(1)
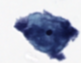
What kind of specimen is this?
Cervical Pap test under the microscope.
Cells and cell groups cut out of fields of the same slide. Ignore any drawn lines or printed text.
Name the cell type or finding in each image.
Read as shift in flora suggestive of bacterial vaginosis.
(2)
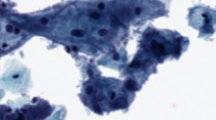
Read as shift in flora suggestive of bacterial vaginosis.
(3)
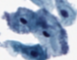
Read as shift in flora suggestive of bacterial vaginosis.